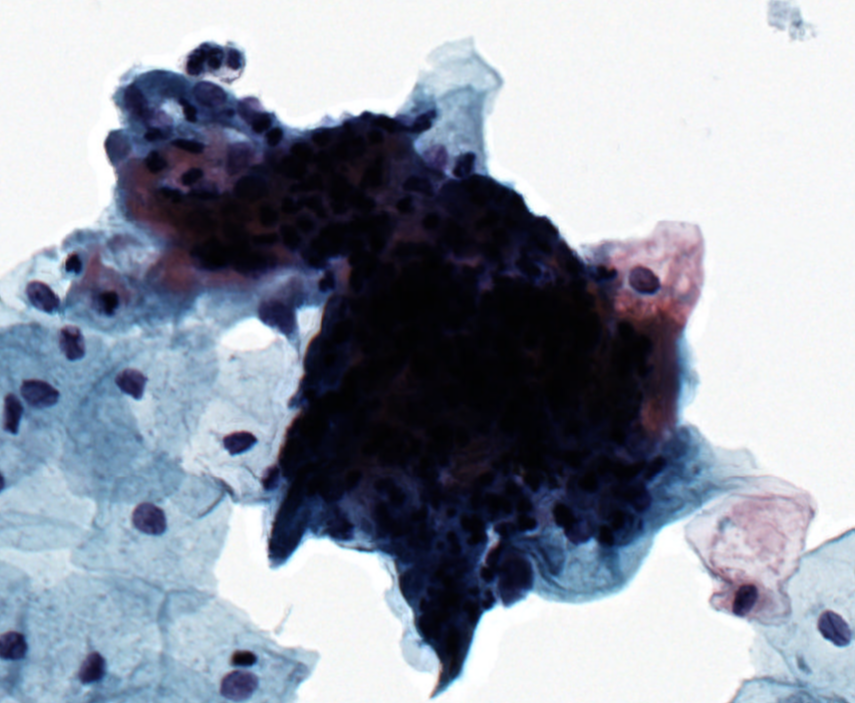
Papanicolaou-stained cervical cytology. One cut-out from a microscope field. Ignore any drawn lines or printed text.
Finding: endometrial cells